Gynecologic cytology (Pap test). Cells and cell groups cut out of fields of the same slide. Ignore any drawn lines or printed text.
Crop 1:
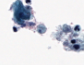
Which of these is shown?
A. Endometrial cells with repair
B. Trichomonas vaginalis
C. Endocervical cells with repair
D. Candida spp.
B. Trichomonas vaginalis
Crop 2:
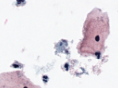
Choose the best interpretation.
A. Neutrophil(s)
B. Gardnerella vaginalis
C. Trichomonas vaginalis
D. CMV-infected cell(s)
C. Trichomonas vaginalis